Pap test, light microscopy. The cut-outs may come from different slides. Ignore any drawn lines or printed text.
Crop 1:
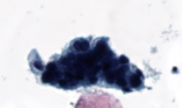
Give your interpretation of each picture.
The finding here is adenocarcinoma in situ.
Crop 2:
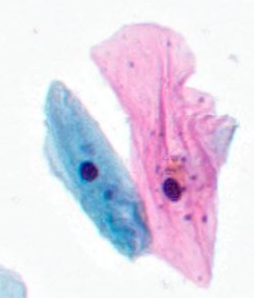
Interpretation: superficial squamous cell(s).
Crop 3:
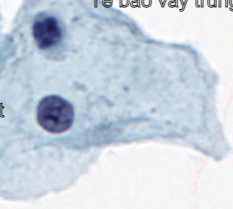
Intermediate squamous cell(s).
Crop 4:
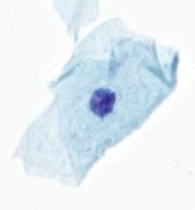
Interpretation: ASC-US.
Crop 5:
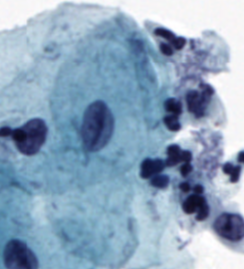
The finding here is intermediate squamous cell(s).
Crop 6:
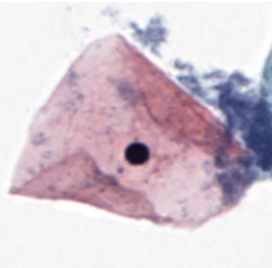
Interpretation: superficial squamous cell(s).
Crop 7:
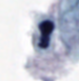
Polymorphonuclear neutrophil(s).
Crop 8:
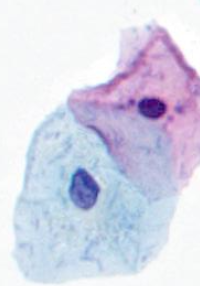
Interpretation: intermediate squamous cell(s).